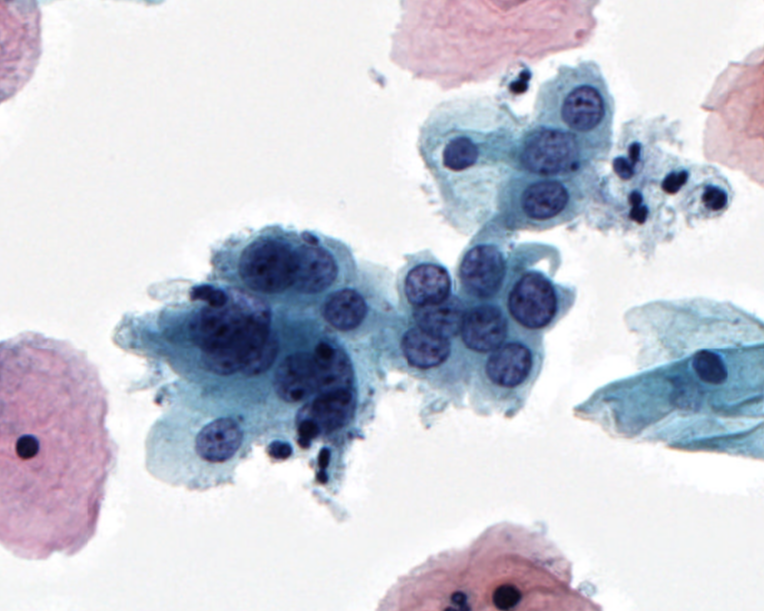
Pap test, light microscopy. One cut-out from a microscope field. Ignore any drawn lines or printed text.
Finding: endocervical cell(s)
Category: normal cellular component